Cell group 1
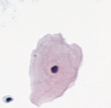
Cervical Pap test under the microscope.
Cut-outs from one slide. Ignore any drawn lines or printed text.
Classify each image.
Interpretation: superficial squamous cell(s).
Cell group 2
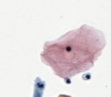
Read as superficial squamous cell(s).
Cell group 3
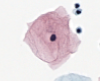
Seen here: superficial squamous cell(s) (category: normal cellular component).
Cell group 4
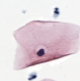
Interpretation: superficial squamous cell(s).